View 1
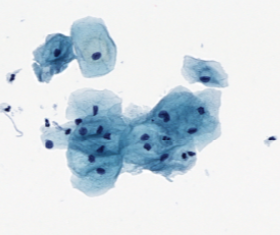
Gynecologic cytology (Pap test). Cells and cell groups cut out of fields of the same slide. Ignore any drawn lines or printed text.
{"finding": "intermediate squamous cell(s)", "category": "normal cellular component"}
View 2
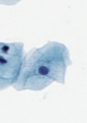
{"finding": "intermediate squamous cell(s)", "category": "normal cellular component"}
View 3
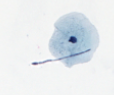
{"finding": "Candida spp.", "category": "organism"}
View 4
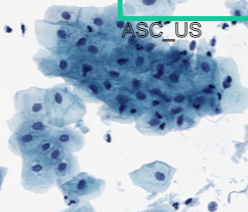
{"finding": "intermediate squamous cell(s)", "category": "normal cellular component"}